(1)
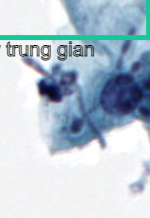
Cervical cytology, Papanicolaou stain.
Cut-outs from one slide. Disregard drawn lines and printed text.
{"finding": "Candida spp.", "category": "organism"}
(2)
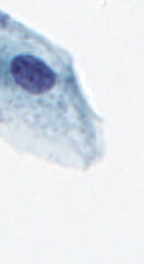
{"finding": "intermediate squamous cell(s)", "category": "normal cellular component"}
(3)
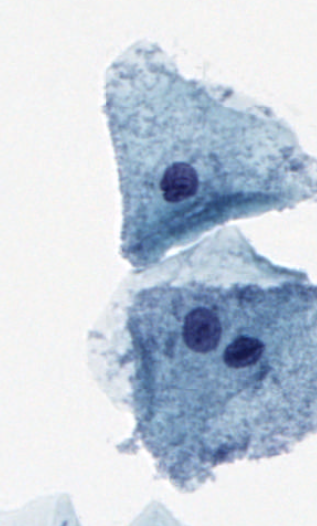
{"finding": "Gardnerella vaginalis", "category": "organism"}